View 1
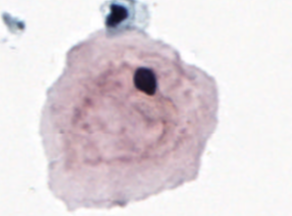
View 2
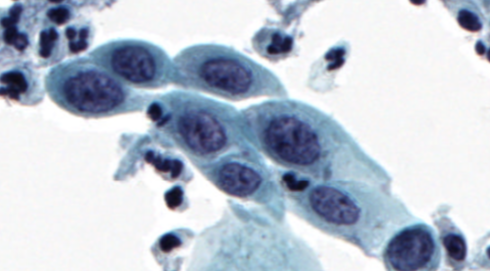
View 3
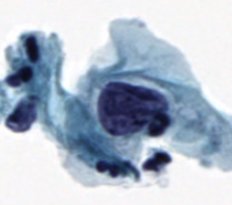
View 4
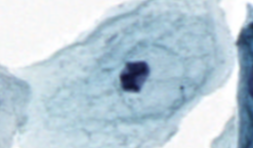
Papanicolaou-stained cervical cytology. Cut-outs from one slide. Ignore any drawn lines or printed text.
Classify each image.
View 1: superficial squamous cell(s)
View 2: atypical squamous cells, cannot exclude HSIL (ASC-H)
View 3: LSIL
View 4: superficial squamous cell(s)